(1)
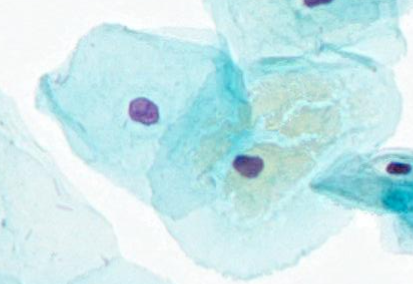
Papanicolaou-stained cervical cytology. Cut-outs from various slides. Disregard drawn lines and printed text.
Intermediate squamous cell(s). Category: normal cellular component.
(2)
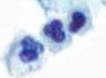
Read as neutrophil(s).
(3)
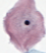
Superficial squamous cell(s).